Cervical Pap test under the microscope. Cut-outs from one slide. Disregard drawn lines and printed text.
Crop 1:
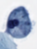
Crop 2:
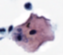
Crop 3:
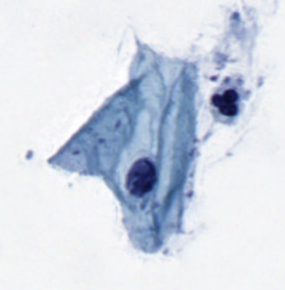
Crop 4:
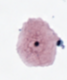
Crop 1: ASC-US
Crop 2: superficial squamous cell(s)
Crop 3: intermediate squamous cell(s)
Crop 4: superficial squamous cell(s)